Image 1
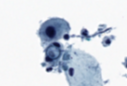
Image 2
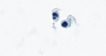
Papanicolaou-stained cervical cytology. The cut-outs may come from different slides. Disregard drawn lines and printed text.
Image 1: squamous metaplasia
Image 2: neutrophil(s)